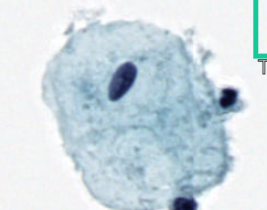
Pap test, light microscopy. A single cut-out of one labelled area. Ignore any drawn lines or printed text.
Intermediate squamous cell(s).